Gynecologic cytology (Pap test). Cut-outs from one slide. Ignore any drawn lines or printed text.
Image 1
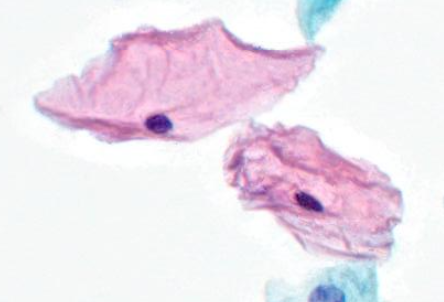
Seen here: superficial squamous cell(s) (category: normal cellular component).
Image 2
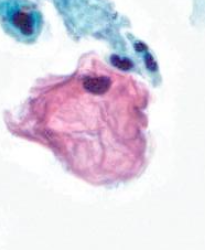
This shows superficial squamous cell(s).
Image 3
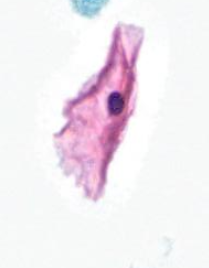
This shows superficial squamous cell(s).
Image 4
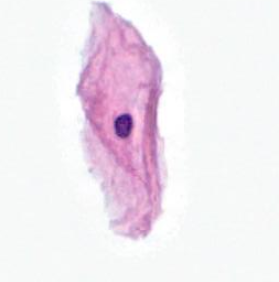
Superficial squamous cell(s). Category: normal cellular component.
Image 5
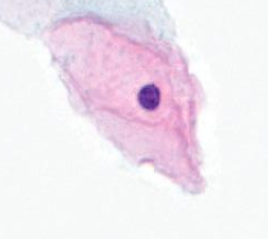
Interpretation: superficial squamous cell(s).
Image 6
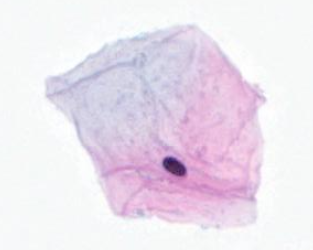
Superficial squamous cell(s). Category: normal cellular component.
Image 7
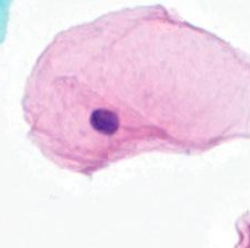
Interpretation: superficial squamous cell(s).
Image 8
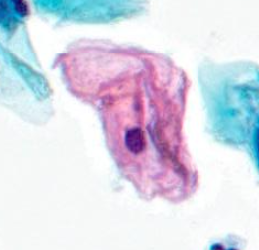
Seen here: superficial squamous cell(s) (category: normal cellular component).